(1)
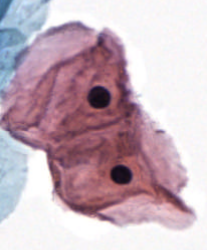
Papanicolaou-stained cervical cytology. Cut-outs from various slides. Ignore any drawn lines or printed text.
Finding: superficial squamous cell(s)
Category: normal cellular component
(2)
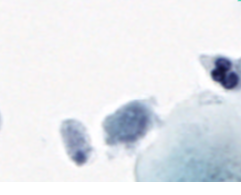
Finding: Trichomonas vaginalis
Category: organism
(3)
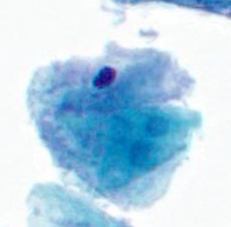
Finding: Gardnerella vaginalis (shift in flora suggestive of bacterial vaginosis)
Category: organism
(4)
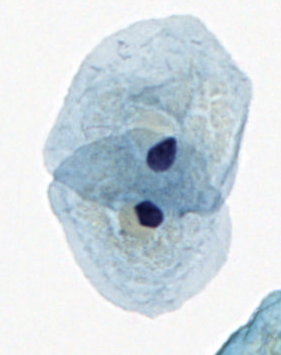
Finding: intermediate squamous cell(s)
Category: normal cellular component
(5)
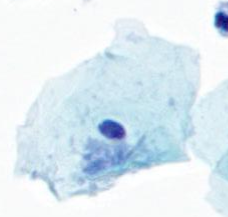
Finding: intermediate squamous cell(s)
Category: normal cellular component
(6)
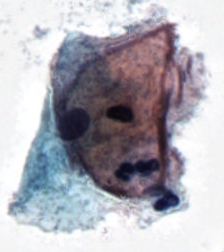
Finding: superficial squamous cell(s)
Category: normal cellular component